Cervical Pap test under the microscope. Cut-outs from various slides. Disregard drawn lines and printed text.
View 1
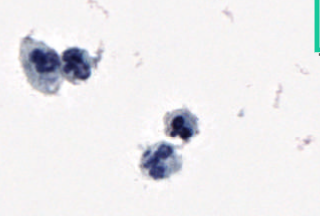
Finding: polymorphonuclear neutrophil(s)
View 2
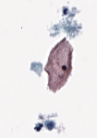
Finding: superficial squamous cell(s)
Category: normal cellular component
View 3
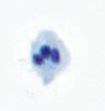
Finding: polymorphonuclear neutrophil(s)
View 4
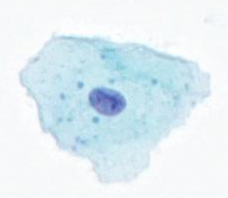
Finding: intermediate squamous cell(s)
Category: normal cellular component
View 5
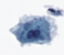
Finding: intermediate squamous cell(s)
Category: normal cellular component
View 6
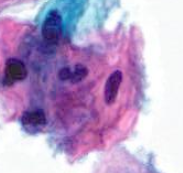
Finding: superficial squamous cell(s)
Category: normal cellular component